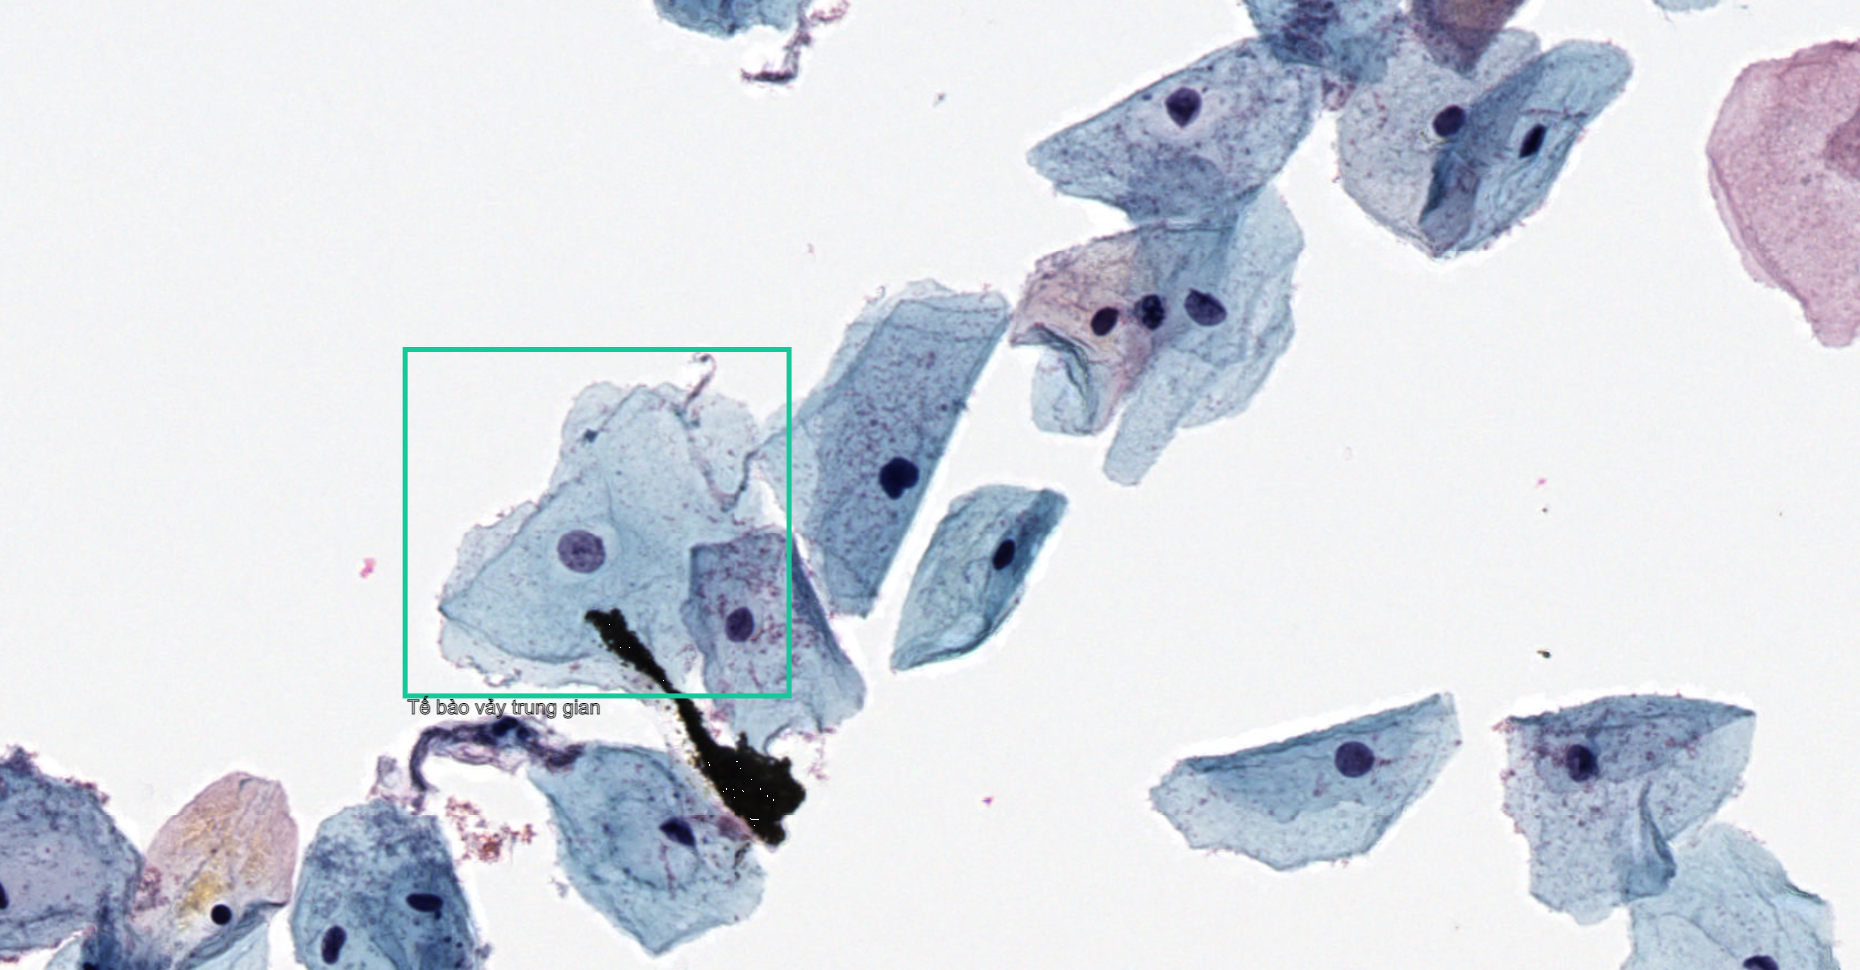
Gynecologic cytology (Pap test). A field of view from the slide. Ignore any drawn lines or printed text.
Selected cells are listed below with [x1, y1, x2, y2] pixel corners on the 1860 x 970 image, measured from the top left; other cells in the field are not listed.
- [405, 350, 789, 696]: intermediate squamous cell(s)
- [473, 723, 851, 969]: intermediate squamous cell(s)
- [998, 32, 1333, 508]: intermediate squamous cell(s)
- [1108, 683, 1491, 891]: intermediate squamous cell(s)
- [1304, 7, 1644, 282]: superficial squamous cell(s)
- [1489, 670, 1791, 951]: intermediate squamous cell(s)